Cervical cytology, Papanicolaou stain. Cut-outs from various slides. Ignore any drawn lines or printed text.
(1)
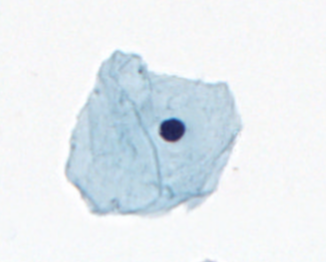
The finding here is superficial squamous cell(s).
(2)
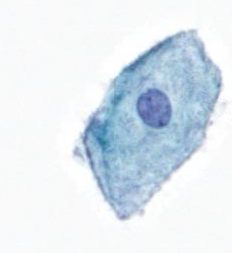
This shows Gardnerella vaginalis.
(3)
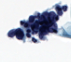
Seen here: HSIL (category: epithelial cell abnormality, squamous).
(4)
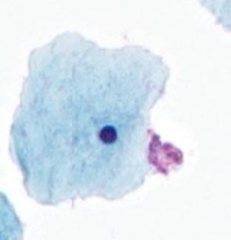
Seen here: superficial squamous cell(s) (category: normal cellular component).
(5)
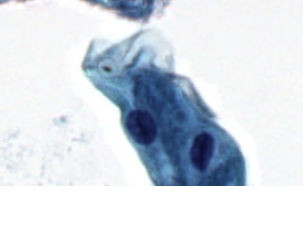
Read as intermediate squamous cell(s).